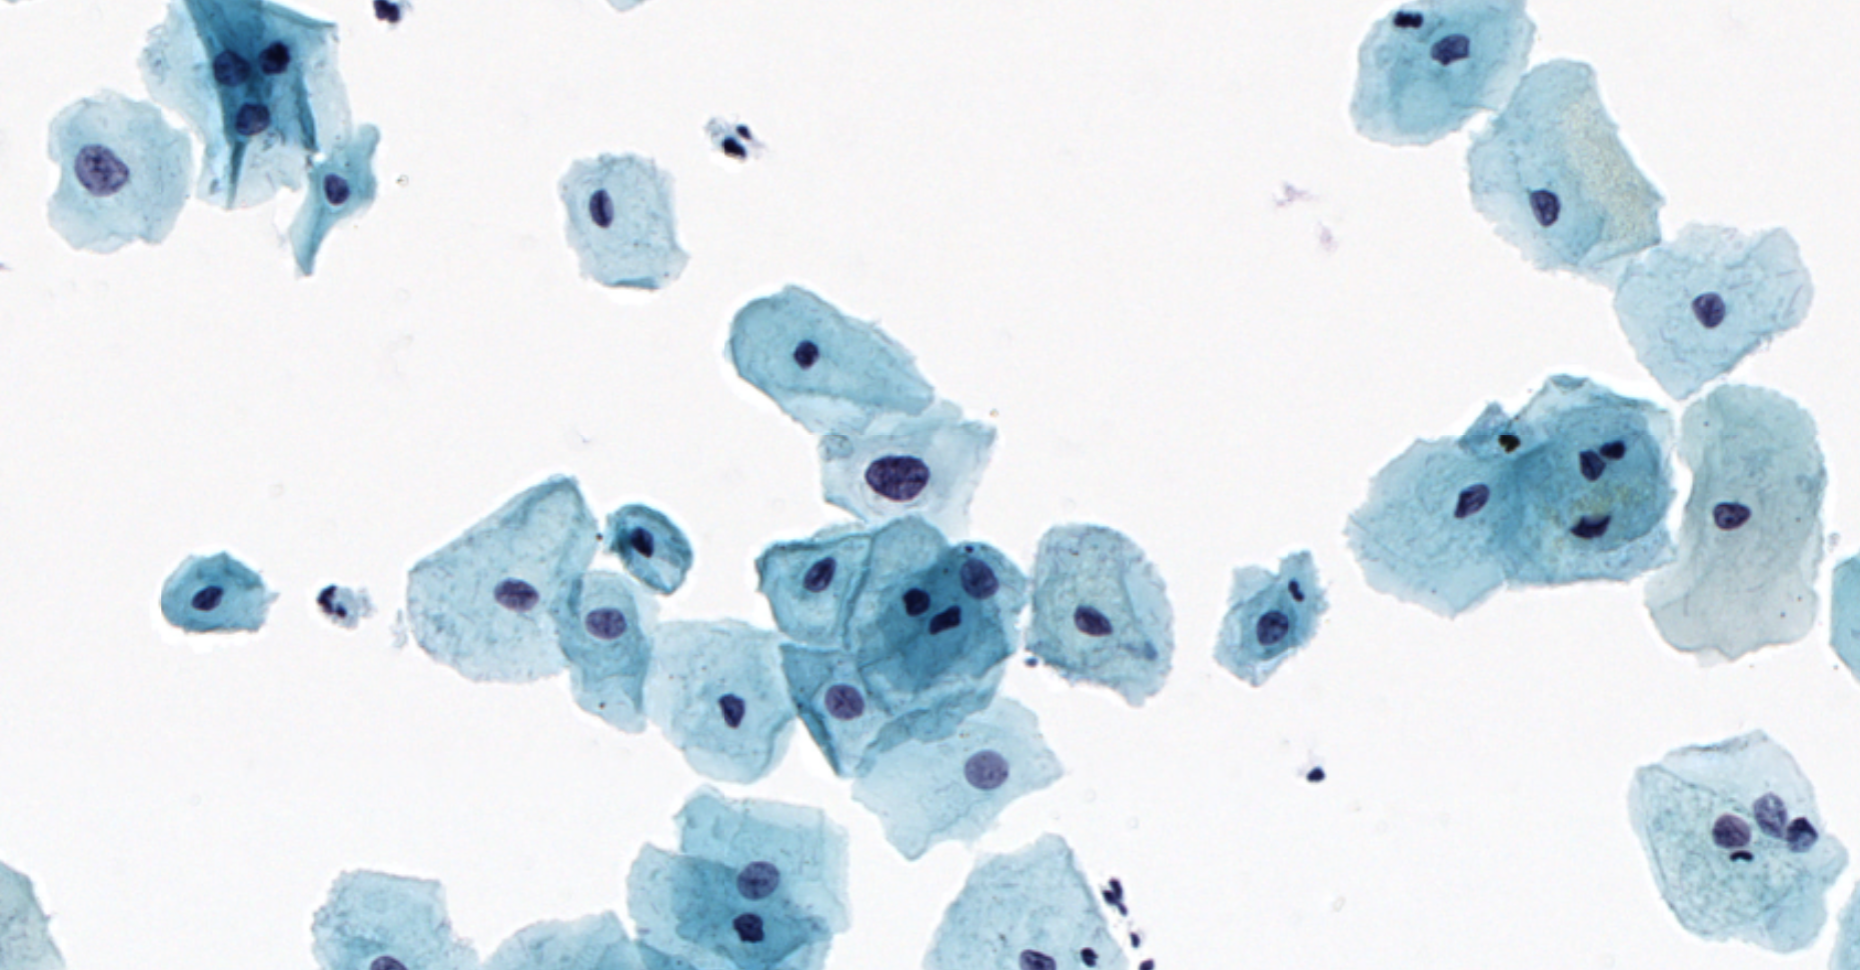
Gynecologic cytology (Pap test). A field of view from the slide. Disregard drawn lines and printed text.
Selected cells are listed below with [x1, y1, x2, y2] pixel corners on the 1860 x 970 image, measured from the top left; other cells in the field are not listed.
- [62, 92, 231, 287]: ASC-US
- [133, 525, 310, 685]: squamous metaplasia
- [283, 106, 449, 297]: intermediate squamous cell(s)
- [360, 469, 642, 711]: intermediate squamous cell(s)
- [483, 128, 767, 359]: intermediate squamous cell(s)
- [794, 351, 1024, 567]: ASC-US
- [824, 663, 1075, 855]: intermediate squamous cell(s)
- [1123, 508, 1390, 733]: intermediate squamous cell(s)
- [1309, 0, 1556, 167]: intermediate squamous cell(s)
- [1598, 729, 1860, 958]: intermediate squamous cell(s)
- [1657, 388, 1843, 668]: intermediate squamous cell(s)